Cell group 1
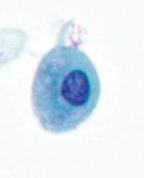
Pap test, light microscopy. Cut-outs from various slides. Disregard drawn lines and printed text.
Squamous metaplasia. Category: non-neoplastic finding.
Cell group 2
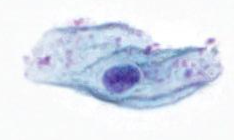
Read as atypical squamous cells of undetermined significance (ASC-US).
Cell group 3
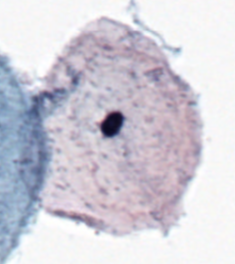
Read as superficial squamous cell(s).
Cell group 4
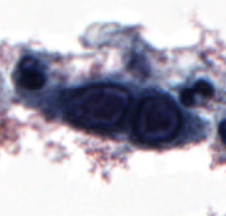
Read as HSV-infected cell(s).
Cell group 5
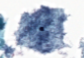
Interpretation: Gardnerella vaginalis.